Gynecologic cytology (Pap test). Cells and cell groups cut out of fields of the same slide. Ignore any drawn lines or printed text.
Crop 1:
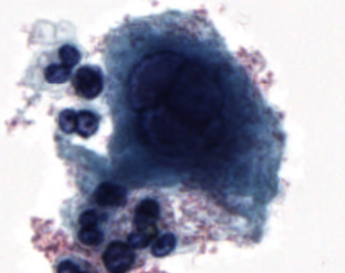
Interpretation: cell(s) infected with herpes simplex virus (HSV).
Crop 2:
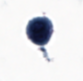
Cell(s) infected with herpes simplex virus (HSV). Category: organism.
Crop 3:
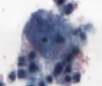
Seen here: Gardnerella vaginalis (category: organism).
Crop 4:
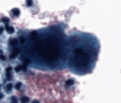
Interpretation: cell(s) infected with herpes simplex virus (HSV).
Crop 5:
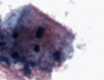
The finding here is Gardnerella vaginalis.
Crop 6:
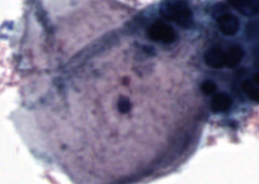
Gardnerella vaginalis. Category: organism.
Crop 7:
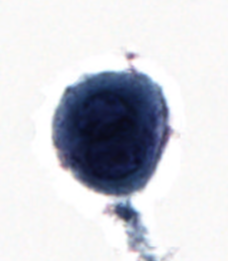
The finding here is cell(s) infected with herpes simplex virus (HSV).
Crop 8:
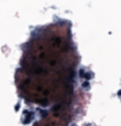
This shows Gardnerella vaginalis.